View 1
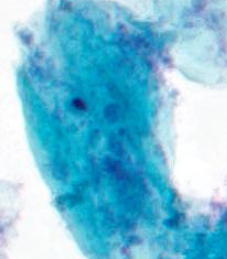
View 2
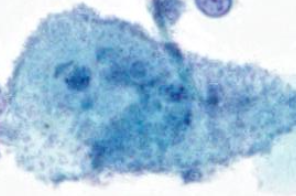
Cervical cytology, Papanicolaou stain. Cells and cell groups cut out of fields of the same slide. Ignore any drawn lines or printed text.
View 1: Gardnerella vaginalis (shift in flora suggestive of bacterial vaginosis)
View 2: Gardnerella vaginalis (shift in flora suggestive of bacterial vaginosis)